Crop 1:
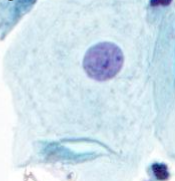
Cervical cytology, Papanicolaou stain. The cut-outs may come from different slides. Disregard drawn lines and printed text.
Finding: intermediate squamous cell(s)
Category: normal cellular component
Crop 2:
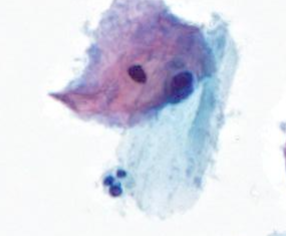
Finding: superficial squamous cell(s)
Category: normal cellular component